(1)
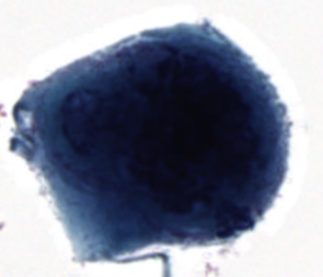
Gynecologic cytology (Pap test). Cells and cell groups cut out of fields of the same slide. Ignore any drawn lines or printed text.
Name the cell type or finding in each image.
Read as cellular changes consistent with herpes simplex virus.
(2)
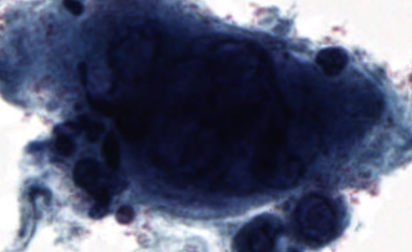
Cellular changes consistent with herpes simplex virus. Category: organism.
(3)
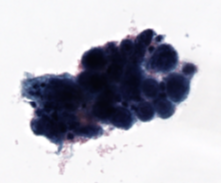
Cellular changes consistent with herpes simplex virus. Category: organism.
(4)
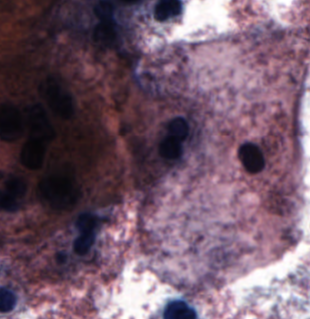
Gardnerella vaginalis.
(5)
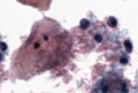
The finding here is Gardnerella vaginalis.
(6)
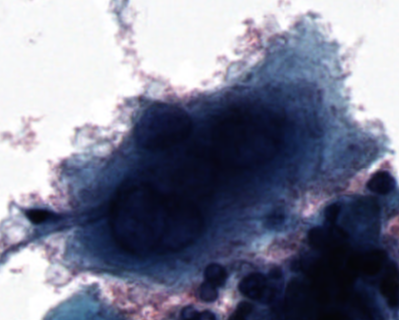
Cellular changes consistent with herpes simplex virus. Category: organism.
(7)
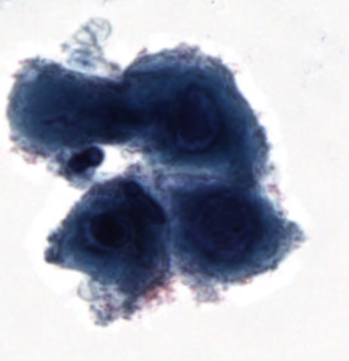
Cellular changes consistent with herpes simplex virus. Category: organism.
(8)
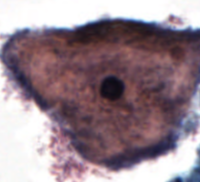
This shows superficial squamous cell(s).